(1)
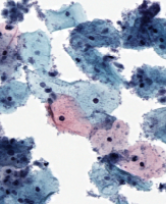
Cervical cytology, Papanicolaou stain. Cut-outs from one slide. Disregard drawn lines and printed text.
{"finding": "Gardnerella vaginalis", "category": "organism"}
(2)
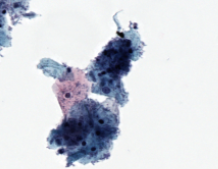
{"finding": "Gardnerella vaginalis", "category": "organism"}
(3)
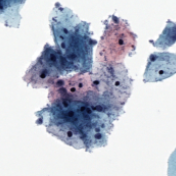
{"finding": "Gardnerella vaginalis", "category": "organism"}
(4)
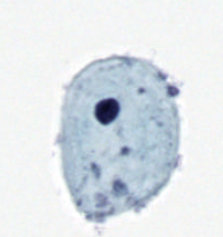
{"finding": "Gardnerella vaginalis", "category": "organism"}
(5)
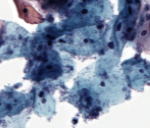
{"finding": "Gardnerella vaginalis", "category": "organism"}